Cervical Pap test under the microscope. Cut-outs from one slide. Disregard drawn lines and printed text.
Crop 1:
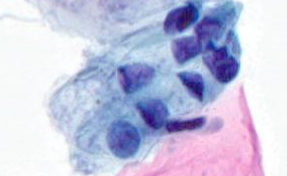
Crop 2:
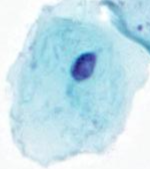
Crop 1: endocervical glandular cell(s)
Crop 2: intermediate squamous cell(s)